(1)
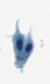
Gynecologic cytology (Pap test).
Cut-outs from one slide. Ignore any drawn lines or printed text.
{"finding": "squamous metaplasia", "category": "non-neoplastic finding"}
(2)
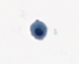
{"finding": "parabasal cell(s)", "category": "normal cellular component"}